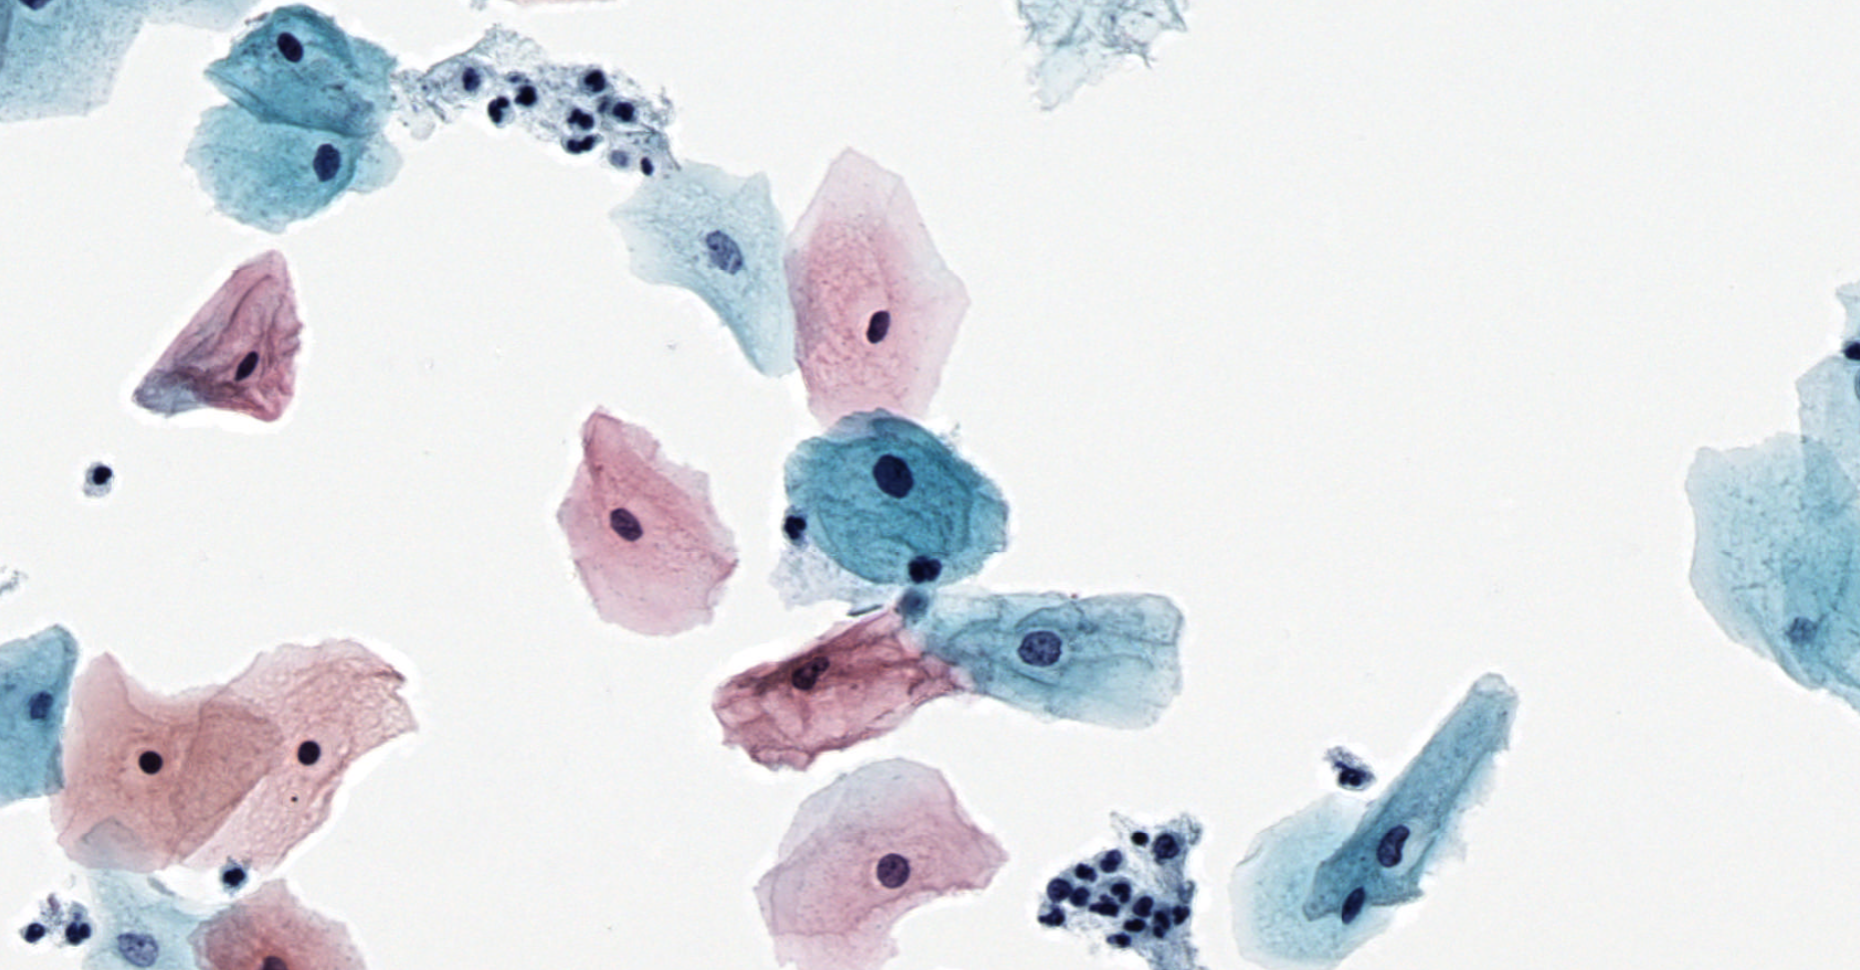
Papanicolaou-stained cervical cytology.
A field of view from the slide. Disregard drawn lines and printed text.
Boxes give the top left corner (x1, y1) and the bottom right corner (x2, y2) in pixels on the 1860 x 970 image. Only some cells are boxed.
- x1=742, y1=335, x2=1088, y2=658: intermediate squamous cell(s)